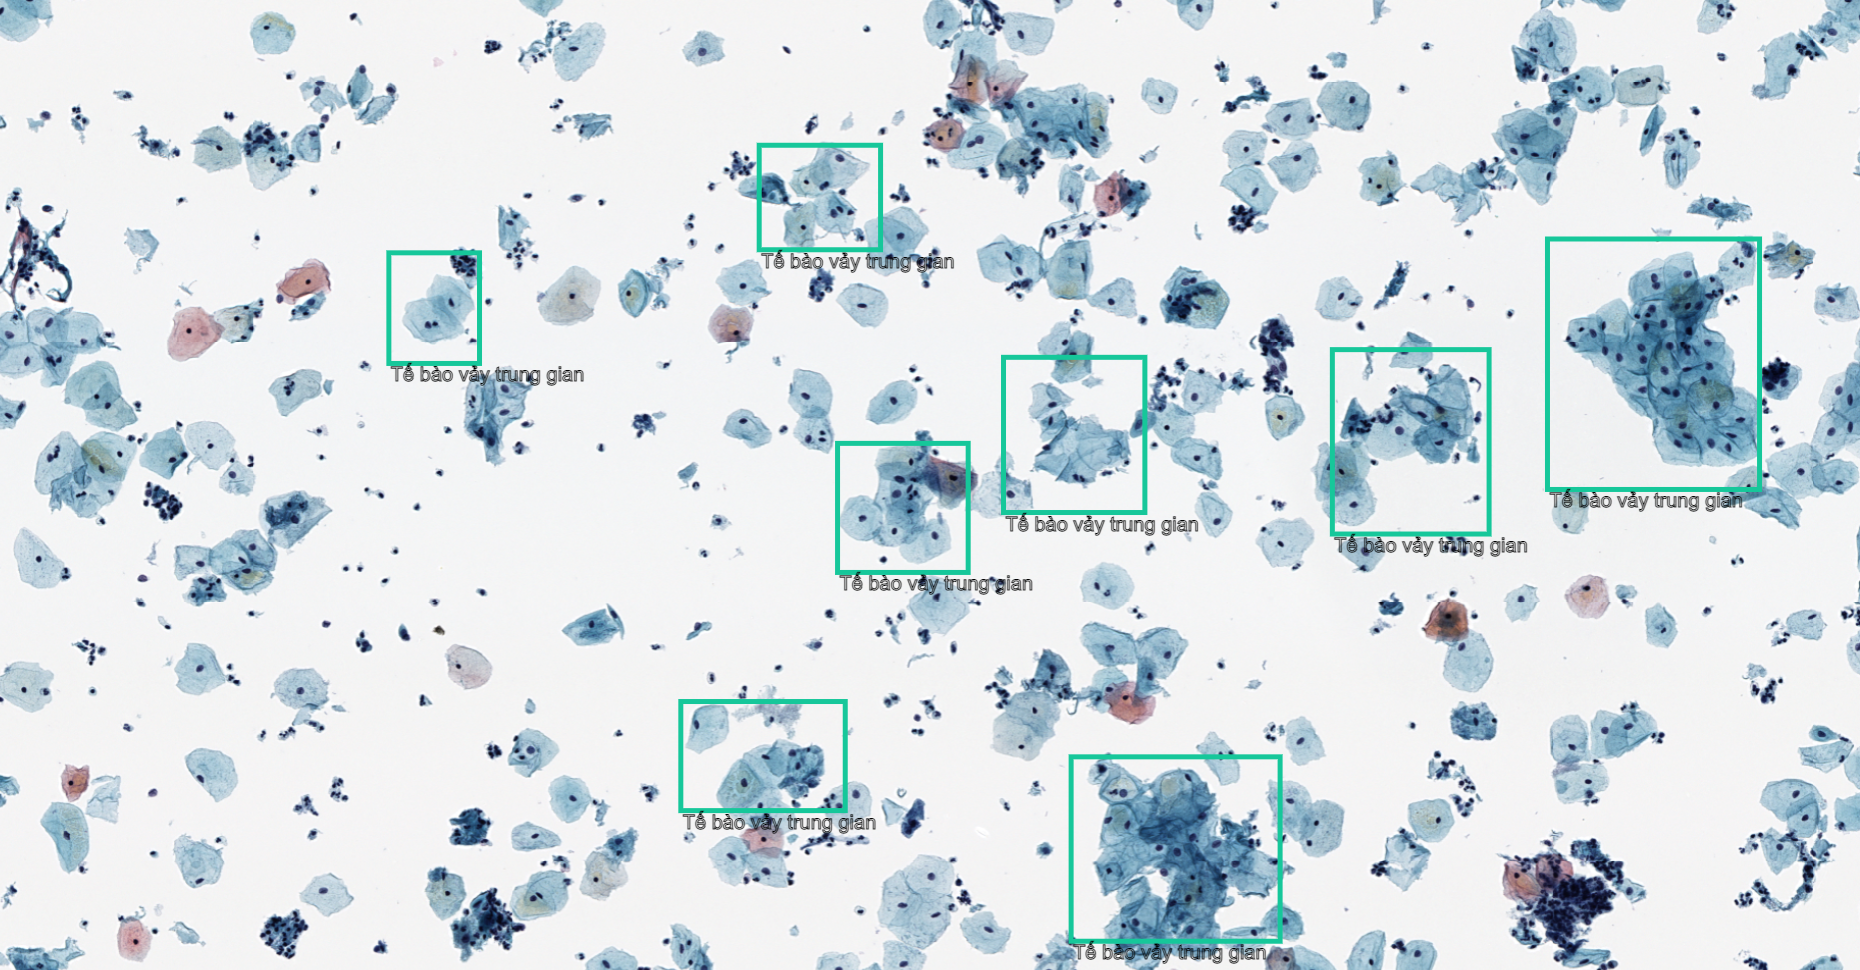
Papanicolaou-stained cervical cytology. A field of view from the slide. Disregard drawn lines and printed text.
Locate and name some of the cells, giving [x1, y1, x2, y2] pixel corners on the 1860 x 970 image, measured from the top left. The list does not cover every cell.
- [103, 900, 158, 970]: superficial squamous cell(s)
- [157, 288, 234, 374]: superficial squamous cell(s)
- [280, 247, 334, 322]: superficial squamous cell(s)
- [389, 253, 480, 363]: intermediate squamous cell(s)
- [681, 702, 845, 811]: intermediate squamous cell(s)
- [698, 296, 756, 353]: superficial squamous cell(s)
- [759, 145, 881, 250]: intermediate squamous cell(s)
- [838, 443, 968, 572]: intermediate squamous cell(s)
- [1004, 357, 1145, 513]: intermediate squamous cell(s)
- [1071, 757, 1280, 941]: intermediate squamous cell(s)
- [1560, 559, 1623, 643]: superficial squamous cell(s)